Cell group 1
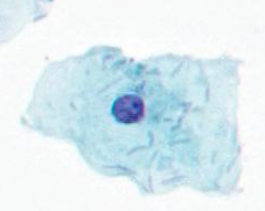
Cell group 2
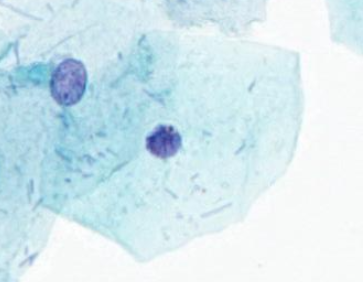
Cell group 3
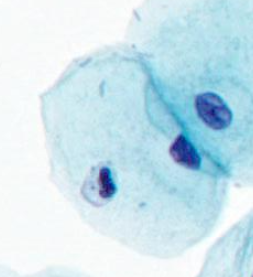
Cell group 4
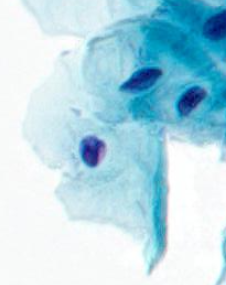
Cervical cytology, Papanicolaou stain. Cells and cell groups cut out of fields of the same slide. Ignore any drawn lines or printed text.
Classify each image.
Cell group 1: superficial squamous cell(s)
Cell group 2: superficial squamous cell(s)
Cell group 3: superficial squamous cell(s)
Cell group 4: superficial squamous cell(s)